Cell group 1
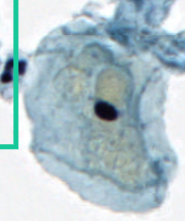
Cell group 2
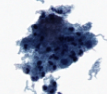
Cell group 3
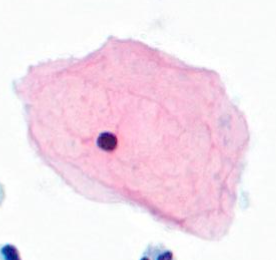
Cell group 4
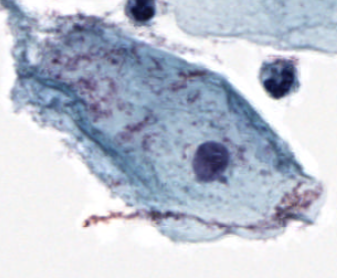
Cervical Pap test under the microscope.
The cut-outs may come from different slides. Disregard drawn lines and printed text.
Cell group 1: intermediate squamous cell(s)
Cell group 2: parabasal cell(s)
Cell group 3: superficial squamous cell(s)
Cell group 4: Gardnerella vaginalis